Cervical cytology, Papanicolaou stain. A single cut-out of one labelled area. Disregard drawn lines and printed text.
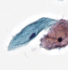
Seen here: superficial squamous cell(s) (category: normal cellular component).